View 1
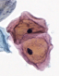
Cervical cytology, Papanicolaou stain.
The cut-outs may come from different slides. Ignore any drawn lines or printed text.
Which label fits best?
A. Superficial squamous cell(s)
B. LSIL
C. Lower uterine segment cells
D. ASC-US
A. Superficial squamous cell(s)
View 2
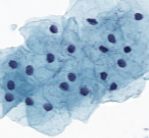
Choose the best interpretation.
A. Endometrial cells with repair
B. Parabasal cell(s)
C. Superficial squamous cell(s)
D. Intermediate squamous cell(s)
D. Intermediate squamous cell(s)
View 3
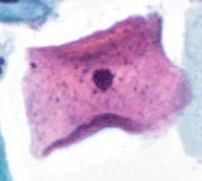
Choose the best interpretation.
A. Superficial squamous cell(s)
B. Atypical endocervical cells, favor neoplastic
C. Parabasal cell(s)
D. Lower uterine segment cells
A. Superficial squamous cell(s)